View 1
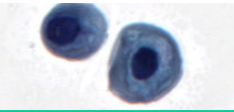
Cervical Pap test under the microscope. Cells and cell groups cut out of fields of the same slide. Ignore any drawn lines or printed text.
Seen here: parabasal cell(s) (category: normal cellular component).
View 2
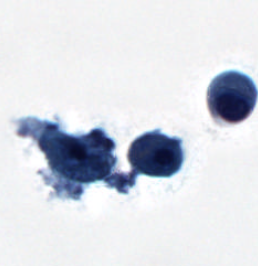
Read as basal cell(s).
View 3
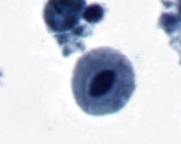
This shows parabasal cell(s).